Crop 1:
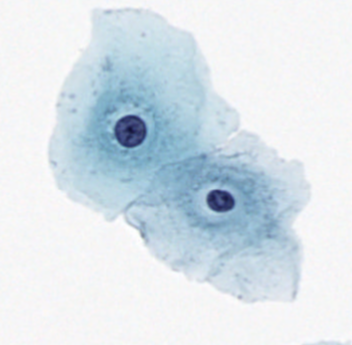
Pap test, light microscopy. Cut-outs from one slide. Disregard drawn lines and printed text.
Finding: intermediate squamous cell(s)
Category: normal cellular component
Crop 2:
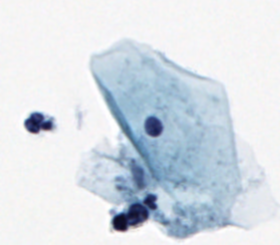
Finding: superficial squamous cell(s)
Category: normal cellular component
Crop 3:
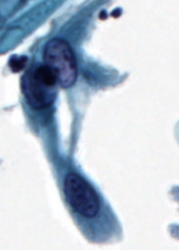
Finding: squamous cell(s) with repair
Category: non-neoplastic finding
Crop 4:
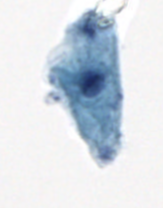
Finding: intermediate squamous cell(s)
Category: normal cellular component
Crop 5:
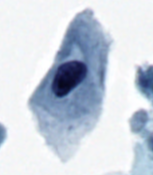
Finding: ASC-US
Category: epithelial cell abnormality, squamous
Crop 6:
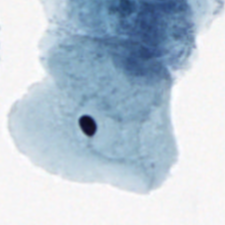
Finding: superficial squamous cell(s)
Category: normal cellular component
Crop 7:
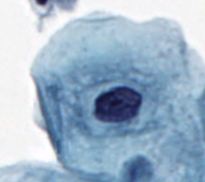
Finding: intermediate squamous cell(s)
Category: normal cellular component
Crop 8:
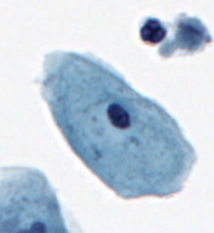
Finding: intermediate squamous cell(s)
Category: normal cellular component